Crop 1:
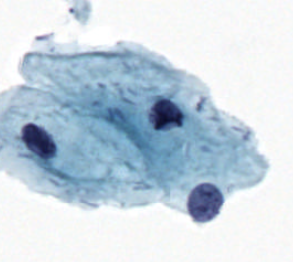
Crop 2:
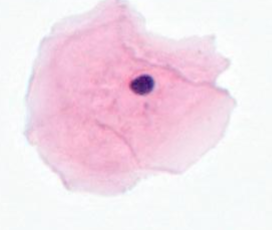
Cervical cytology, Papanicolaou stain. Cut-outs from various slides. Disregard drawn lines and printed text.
{"crop_1": "intermediate squamous cell(s)", "crop_2": "superficial squamous cell(s)"}